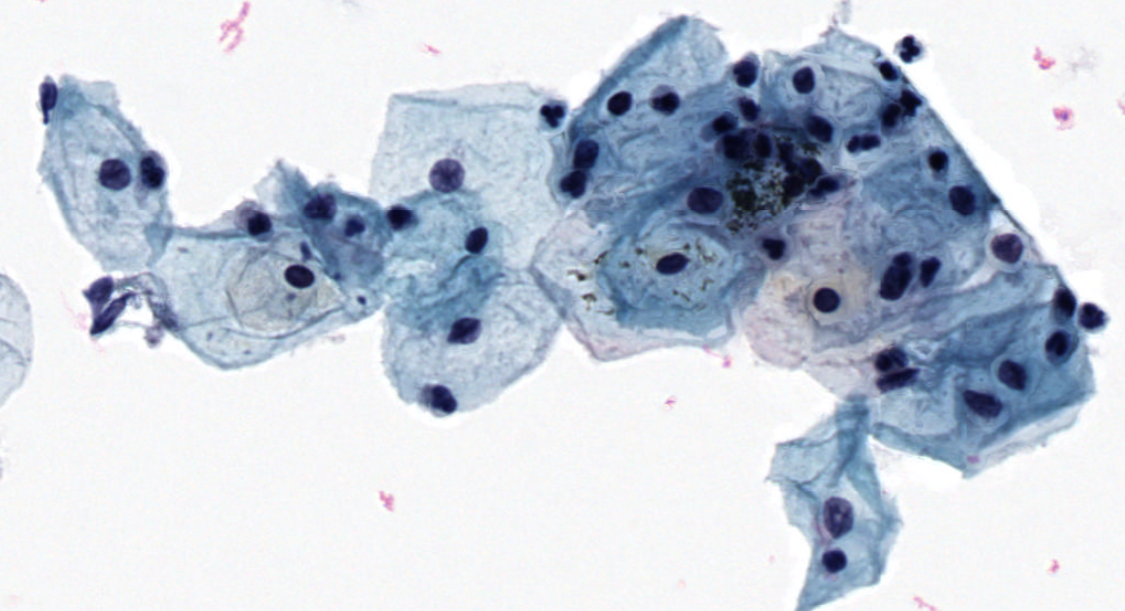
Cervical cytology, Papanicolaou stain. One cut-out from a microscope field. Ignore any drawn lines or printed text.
Seen here: intermediate squamous cell(s) (category: normal cellular component).